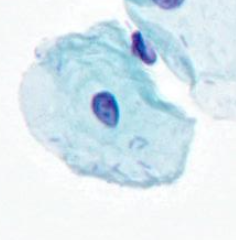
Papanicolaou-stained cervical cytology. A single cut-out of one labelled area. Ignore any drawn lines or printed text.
{"finding": "intermediate squamous cell(s)", "category": "normal cellular component"}